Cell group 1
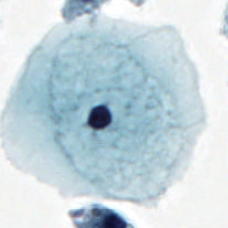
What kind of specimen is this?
Cervical cytology, Papanicolaou stain.
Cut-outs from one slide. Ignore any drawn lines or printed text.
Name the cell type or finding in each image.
Superficial squamous cell(s). Category: normal cellular component.
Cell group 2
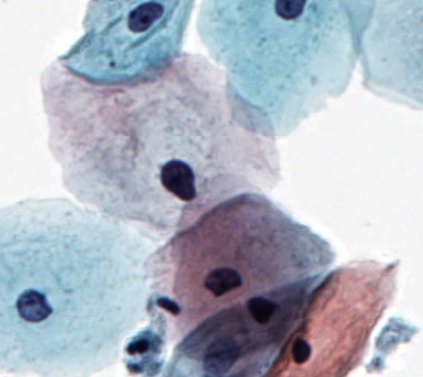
Interpretation: intermediate squamous cell(s).
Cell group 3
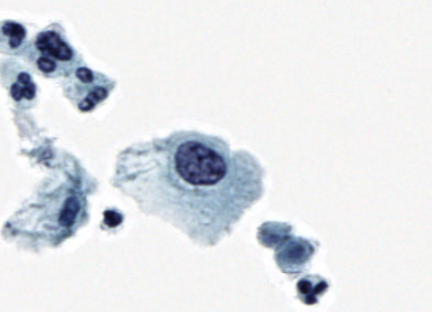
This shows squamous cell(s) with repair.